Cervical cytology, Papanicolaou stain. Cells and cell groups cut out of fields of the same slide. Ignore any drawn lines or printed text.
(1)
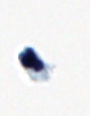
Finding: polymorphonuclear neutrophil(s)
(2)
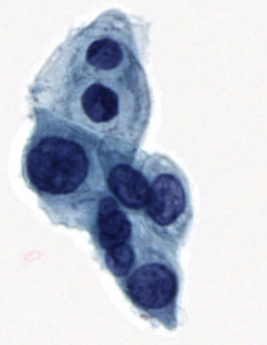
Finding: low-grade squamous intraepithelial lesion (LSIL)
Category: epithelial cell abnormality, squamous
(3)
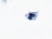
Finding: polymorphonuclear neutrophil(s)
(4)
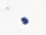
Finding: polymorphonuclear neutrophil(s)
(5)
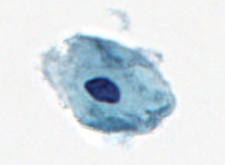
Finding: intermediate squamous cell(s)
Category: normal cellular component